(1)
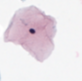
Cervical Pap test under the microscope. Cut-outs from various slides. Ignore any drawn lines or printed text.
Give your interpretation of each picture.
The finding here is superficial squamous cell(s).
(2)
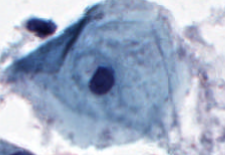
Seen here: intermediate squamous cell(s) (category: normal cellular component).
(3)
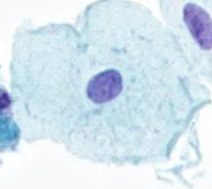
The finding here is intermediate squamous cell(s).
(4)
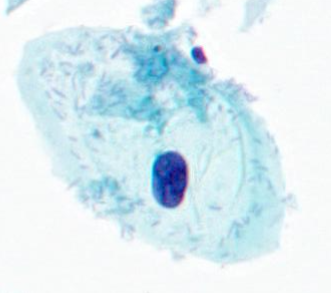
Seen here: atypical squamous cells of undetermined significance (ASC-US) (category: epithelial cell abnormality, squamous).
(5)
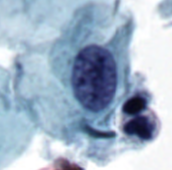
The finding here is intermediate squamous cell(s).
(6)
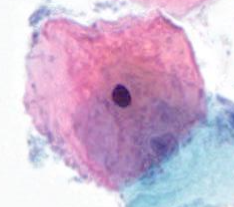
Interpretation: superficial squamous cell(s).
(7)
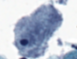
Seen here: shift in flora suggestive of bacterial vaginosis (category: organism).
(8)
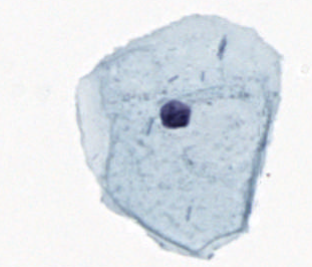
Interpretation: superficial squamous cell(s).